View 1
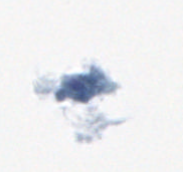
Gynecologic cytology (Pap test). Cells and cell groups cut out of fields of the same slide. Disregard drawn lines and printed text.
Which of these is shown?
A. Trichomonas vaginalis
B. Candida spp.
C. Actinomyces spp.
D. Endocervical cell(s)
A. Trichomonas vaginalis
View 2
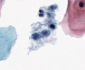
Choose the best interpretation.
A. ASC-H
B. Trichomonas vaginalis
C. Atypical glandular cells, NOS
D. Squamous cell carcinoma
B. Trichomonas vaginalis